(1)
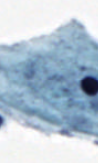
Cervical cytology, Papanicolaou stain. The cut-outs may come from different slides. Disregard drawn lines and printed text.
Superficial squamous cell(s).
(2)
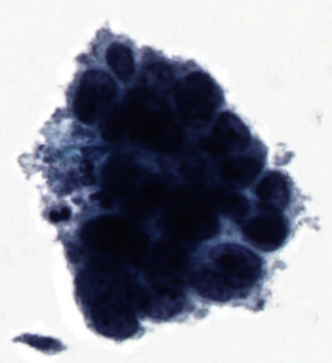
This shows high-grade squamous intraepithelial lesion (HSIL).
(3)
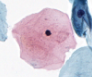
This shows superficial squamous cell(s).